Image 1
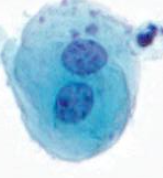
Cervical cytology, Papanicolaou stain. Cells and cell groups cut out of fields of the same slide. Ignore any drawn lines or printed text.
Finding: squamous metaplasia
Category: non-neoplastic finding
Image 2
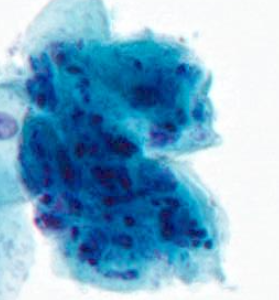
Finding: squamous cell(s) with repair
Category: non-neoplastic finding
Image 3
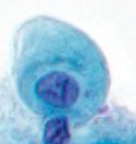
Finding: squamous metaplasia
Category: non-neoplastic finding
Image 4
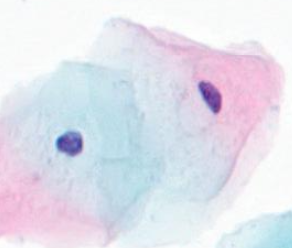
Finding: superficial squamous cell(s)
Category: normal cellular component